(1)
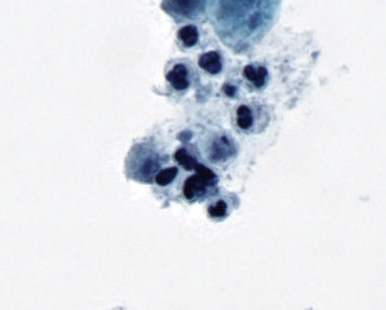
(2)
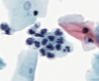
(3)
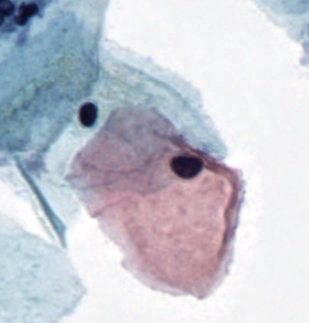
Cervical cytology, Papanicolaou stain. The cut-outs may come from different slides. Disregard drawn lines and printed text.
Image 1: Trichomonas vaginalis
Image 2: neutrophil(s)
Image 3: superficial squamous cell(s)